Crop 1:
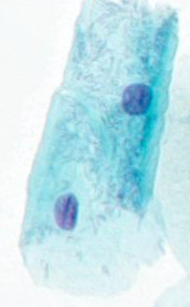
Cervical cytology, Papanicolaou stain.
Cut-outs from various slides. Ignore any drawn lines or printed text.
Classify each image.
Seen here: intermediate squamous cell(s) (category: normal cellular component).
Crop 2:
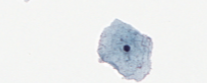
Interpretation: superficial squamous cell(s).
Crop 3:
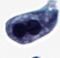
The finding here is low-grade squamous intraepithelial lesion (LSIL).
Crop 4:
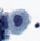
Interpretation: ASC-H.